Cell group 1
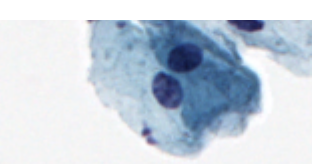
Pap test, light microscopy.
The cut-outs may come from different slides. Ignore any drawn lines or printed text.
Intermediate squamous cell(s).
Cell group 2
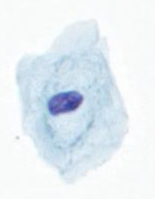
Intermediate squamous cell(s).
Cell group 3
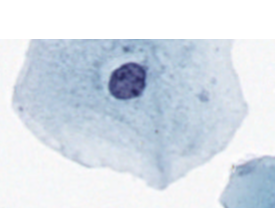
Read as intermediate squamous cell(s).
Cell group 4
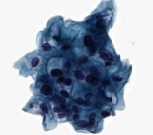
Low-grade squamous intraepithelial lesion (LSIL).
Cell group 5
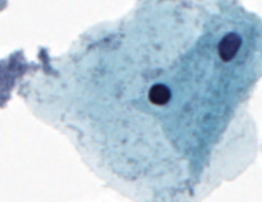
Interpretation: superficial squamous cell(s).
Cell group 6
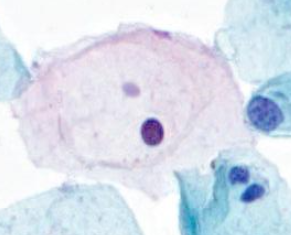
Superficial squamous cell(s).